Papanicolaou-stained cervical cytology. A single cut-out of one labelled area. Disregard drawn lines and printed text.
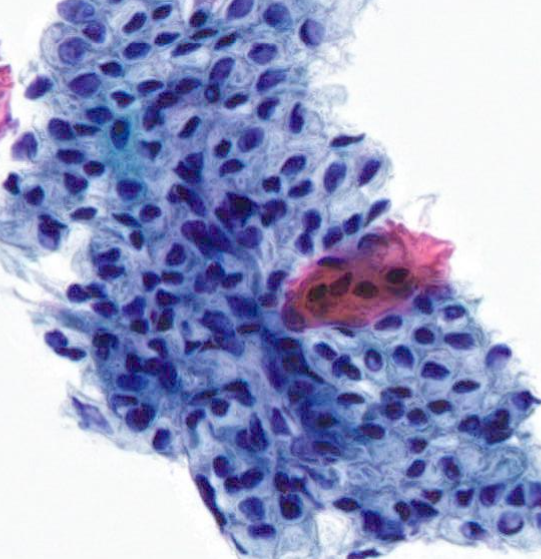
The finding here is endocervical cell(s).